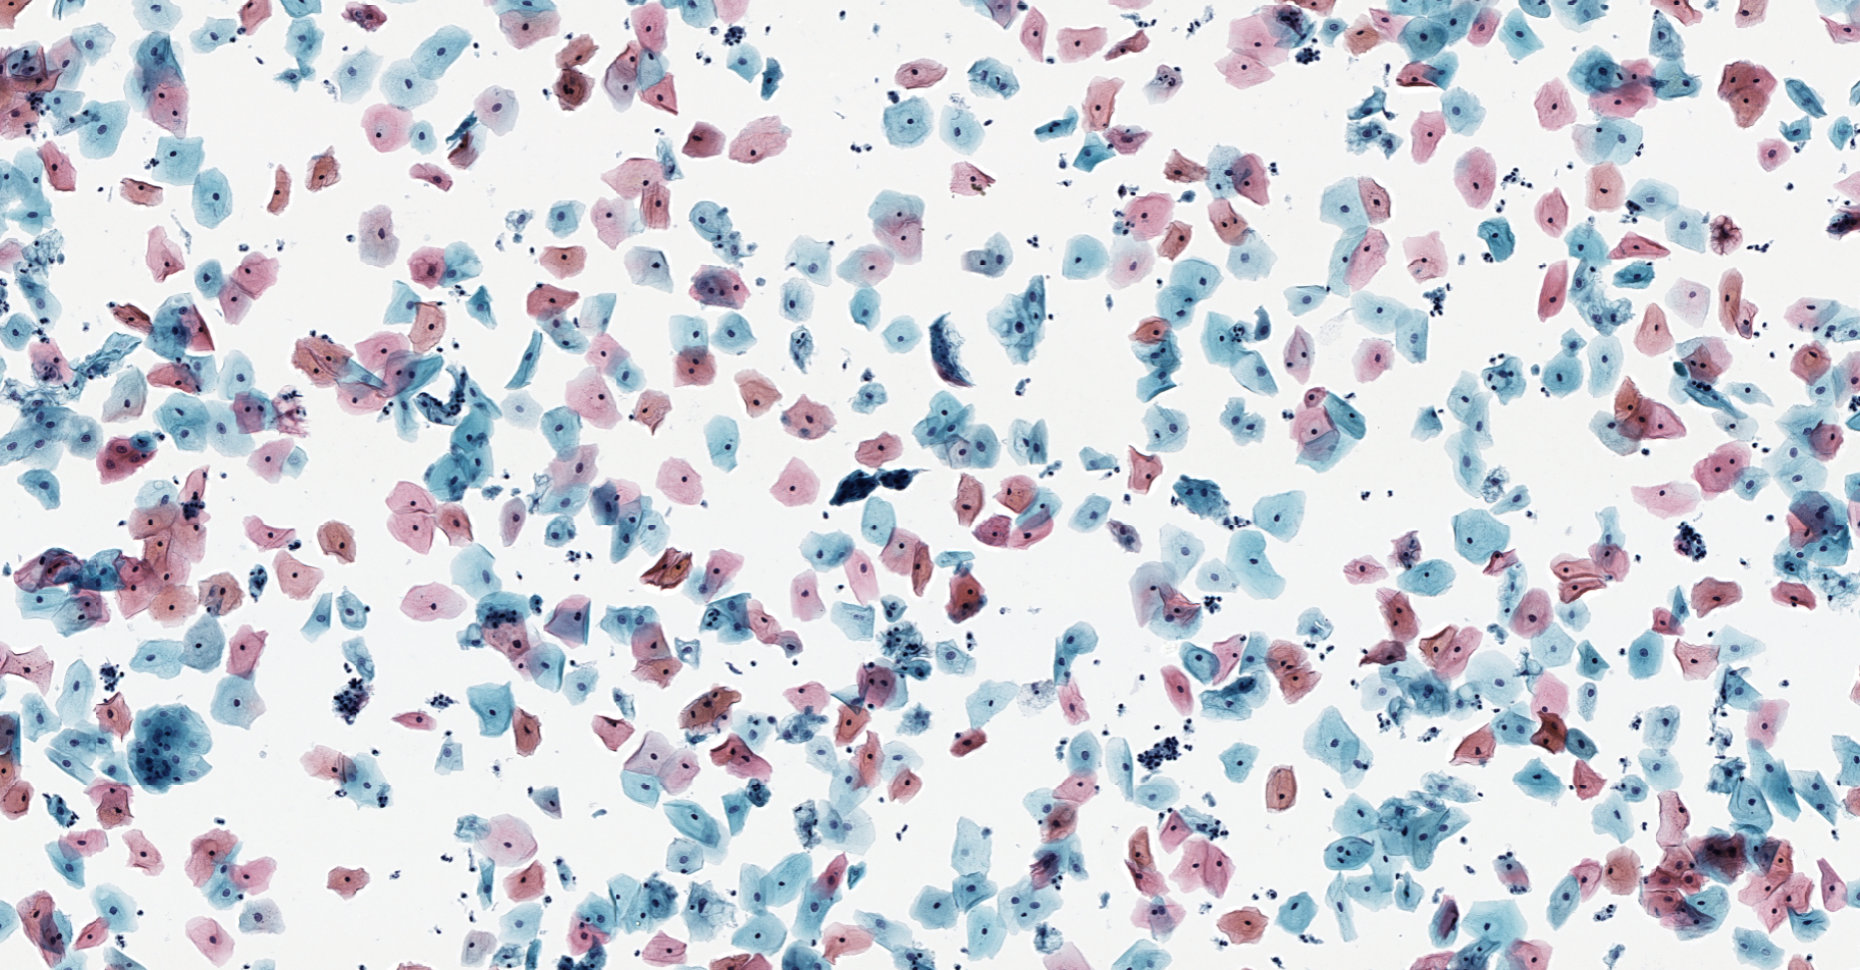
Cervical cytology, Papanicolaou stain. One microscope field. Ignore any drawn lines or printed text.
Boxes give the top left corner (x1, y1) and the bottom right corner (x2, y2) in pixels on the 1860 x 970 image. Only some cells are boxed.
Endocervical cell(s) at x1=826, y1=434, x2=955, y2=554